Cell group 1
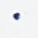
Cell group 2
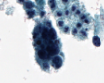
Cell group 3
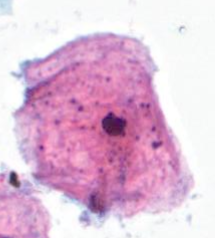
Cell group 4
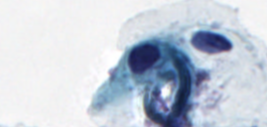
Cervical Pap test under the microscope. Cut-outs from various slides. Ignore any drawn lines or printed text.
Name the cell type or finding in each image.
Cell group 1: polymorphonuclear neutrophil(s)
Cell group 2: ASC-H
Cell group 3: superficial squamous cell(s)
Cell group 4: squamous metaplasia